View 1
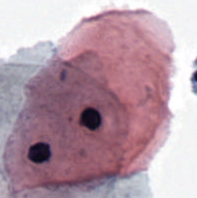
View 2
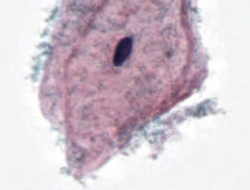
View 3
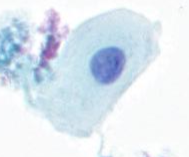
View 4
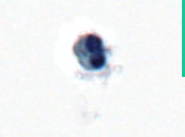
Gynecologic cytology (Pap test).
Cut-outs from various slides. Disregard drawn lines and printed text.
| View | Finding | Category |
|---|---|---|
| 1 | superficial squamous cell(s) | normal cellular component |
| 2 | superficial squamous cell(s) | normal cellular component |
| 3 | intermediate squamous cell(s) | normal cellular component |
| 4 | neutrophil(s) | - |